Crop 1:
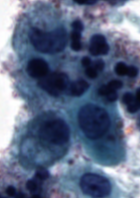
Cervical Pap test under the microscope.
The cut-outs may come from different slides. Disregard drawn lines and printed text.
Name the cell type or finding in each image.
This shows squamous metaplasia.
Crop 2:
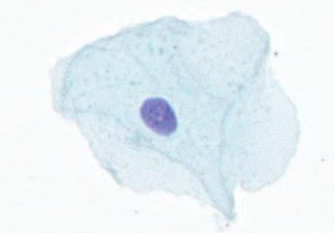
Intermediate squamous cell(s).
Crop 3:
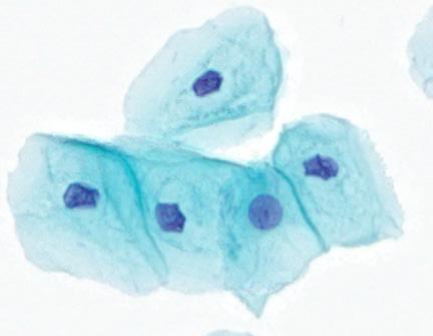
Read as intermediate squamous cell(s).
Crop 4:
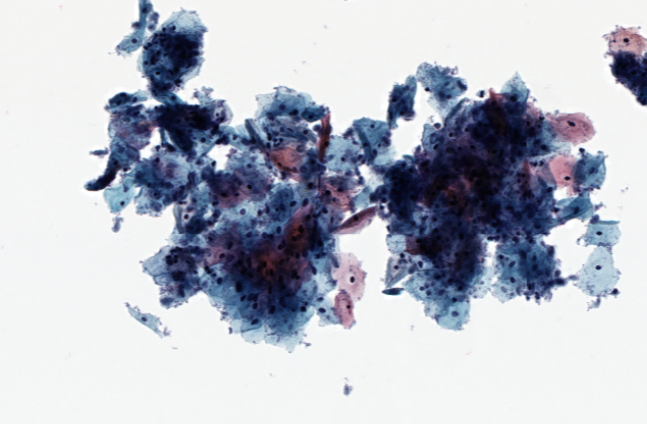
Read as shift in flora suggestive of bacterial vaginosis.